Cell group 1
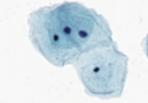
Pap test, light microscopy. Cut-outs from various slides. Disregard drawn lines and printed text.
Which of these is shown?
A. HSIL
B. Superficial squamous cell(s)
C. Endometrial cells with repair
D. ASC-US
B. Superficial squamous cell(s)
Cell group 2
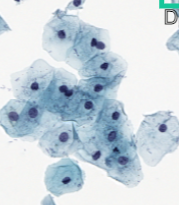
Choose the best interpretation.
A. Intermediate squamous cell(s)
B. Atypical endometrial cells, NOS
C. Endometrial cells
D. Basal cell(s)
A. Intermediate squamous cell(s)